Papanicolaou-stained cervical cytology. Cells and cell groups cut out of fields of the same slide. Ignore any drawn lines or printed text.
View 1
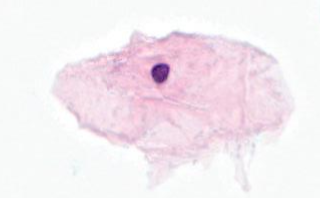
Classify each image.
Interpretation: superficial squamous cell(s).
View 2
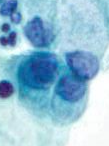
Endocervical glandular cell(s). Category: normal cellular component.
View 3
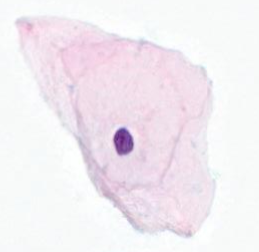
Read as superficial squamous cell(s).
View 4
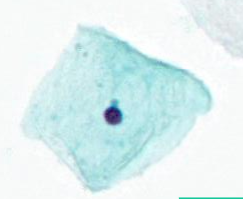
Superficial squamous cell(s).
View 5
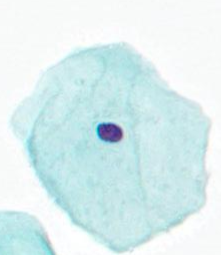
Superficial squamous cell(s).
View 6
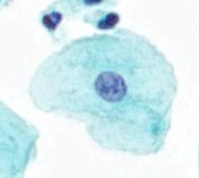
The finding here is intermediate squamous cell(s).